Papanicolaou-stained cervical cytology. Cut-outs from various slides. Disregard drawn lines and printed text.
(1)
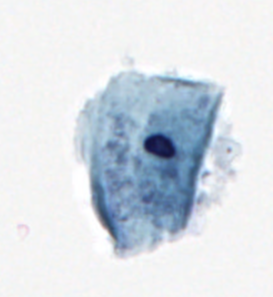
{"finding": "superficial squamous cell(s)", "category": "normal cellular component"}
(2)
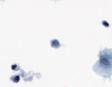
{"finding": "Trichomonas vaginalis", "category": "organism"}
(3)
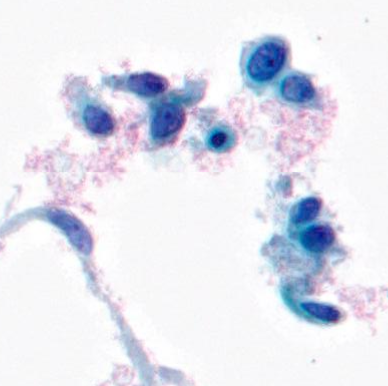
{"finding": "HSIL", "category": "epithelial cell abnormality, squamous"}
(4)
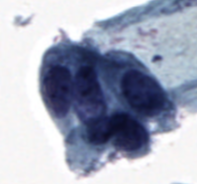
{"finding": "ASC-H", "category": "epithelial cell abnormality, squamous"}
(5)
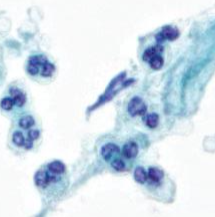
{"finding": "neutrophil(s)"}
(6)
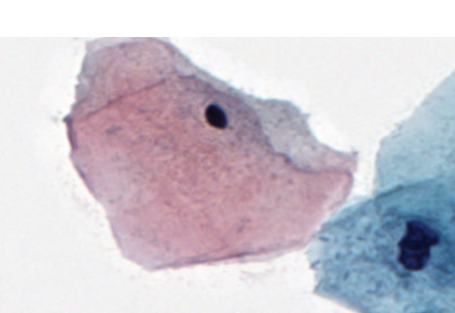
{"finding": "superficial squamous cell(s)", "category": "normal cellular component"}